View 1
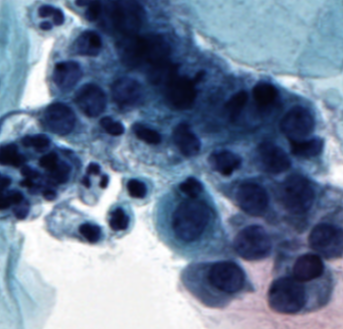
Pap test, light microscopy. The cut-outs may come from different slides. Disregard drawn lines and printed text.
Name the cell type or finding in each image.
Seen here: endocervical cell(s) (category: normal cellular component).
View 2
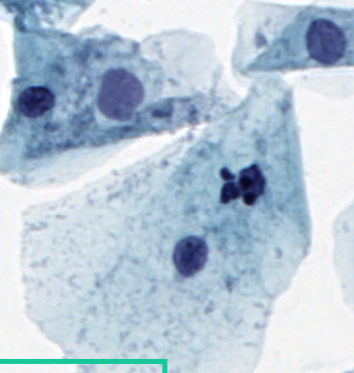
Interpretation: intermediate squamous cell(s).
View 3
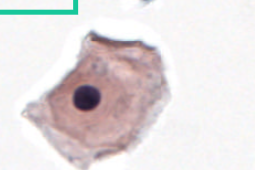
Intermediate squamous cell(s).
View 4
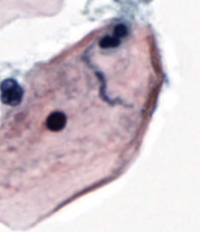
Interpretation: superficial squamous cell(s).
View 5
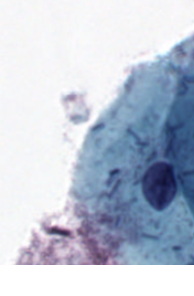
The finding here is intermediate squamous cell(s).